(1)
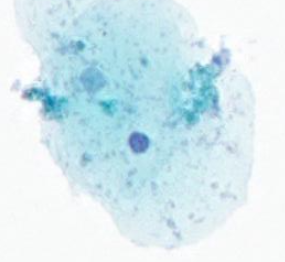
Pap test, light microscopy.
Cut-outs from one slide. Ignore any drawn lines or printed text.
Seen here: superficial squamous cell(s) (category: normal cellular component).
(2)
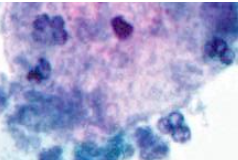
This shows Gardnerella vaginalis.